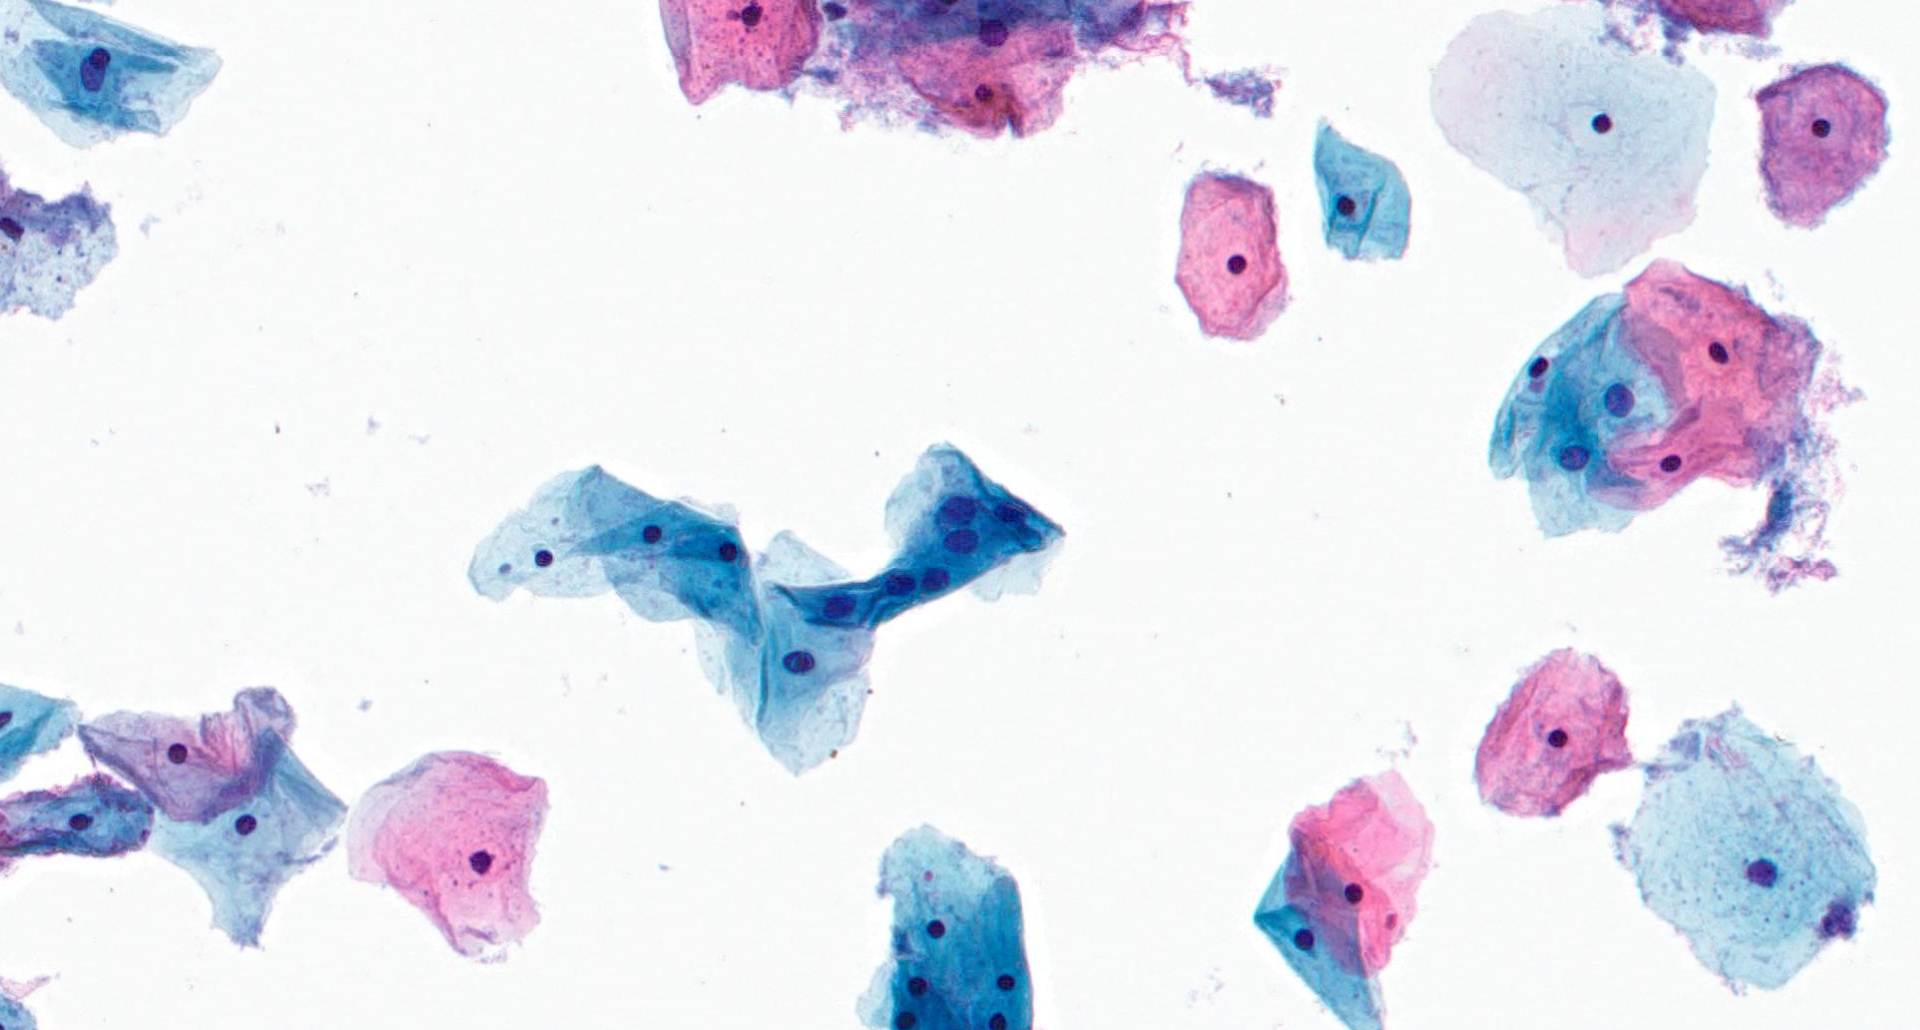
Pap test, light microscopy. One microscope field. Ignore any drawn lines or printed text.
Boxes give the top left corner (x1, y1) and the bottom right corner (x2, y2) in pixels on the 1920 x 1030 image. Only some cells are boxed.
1. Superficial squamous cell(s): x1=317, y1=730, x2=588, y2=1000
2. Superficial squamous cell(s): x1=1157, y1=150, x2=1308, y2=374
3. Superficial squamous cell(s): x1=1298, y1=105, x2=1434, y2=279
4. Superficial squamous cell(s): x1=1462, y1=627, x2=1666, y2=835
5. Superficial squamous cell(s): x1=1595, y1=243, x2=1879, y2=601
6. Superficial squamous cell(s): x1=1608, y1=681, x2=1892, y2=1010